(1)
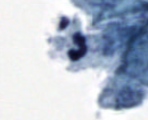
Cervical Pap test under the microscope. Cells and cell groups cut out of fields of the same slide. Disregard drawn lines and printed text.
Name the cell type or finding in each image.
The finding here is polymorphonuclear neutrophil(s).
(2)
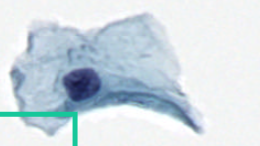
This shows intermediate squamous cell(s).